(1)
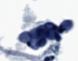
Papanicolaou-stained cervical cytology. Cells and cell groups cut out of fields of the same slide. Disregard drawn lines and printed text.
The finding here is endometrial cells.
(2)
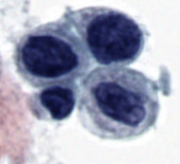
Seen here: high-grade squamous intraepithelial lesion (HSIL) (category: epithelial cell abnormality, squamous).
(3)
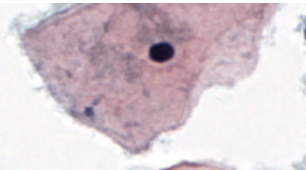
Superficial squamous cell(s).
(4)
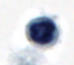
The finding here is lymphocyte(s).